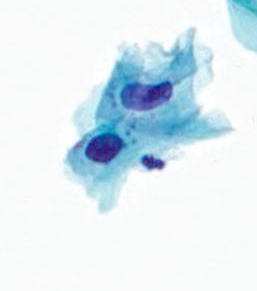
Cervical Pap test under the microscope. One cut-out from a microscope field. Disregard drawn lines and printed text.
The finding here is ASC-US.